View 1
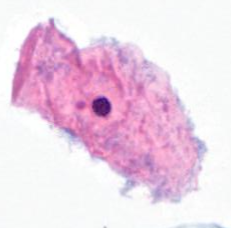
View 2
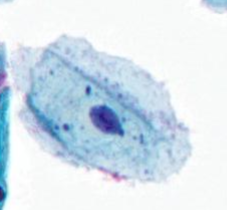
Papanicolaou-stained cervical cytology.
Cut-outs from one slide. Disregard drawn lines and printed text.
View 1: shift in flora suggestive of bacterial vaginosis
View 2: superficial squamous cell(s)